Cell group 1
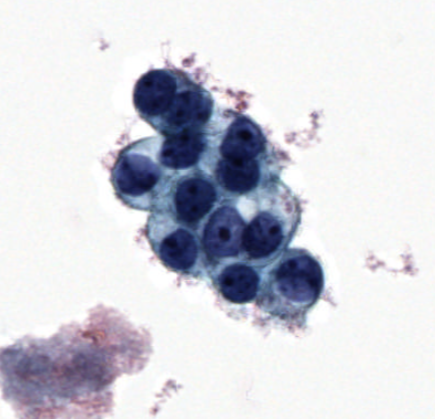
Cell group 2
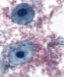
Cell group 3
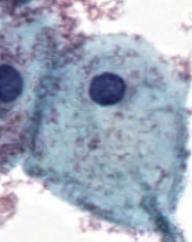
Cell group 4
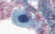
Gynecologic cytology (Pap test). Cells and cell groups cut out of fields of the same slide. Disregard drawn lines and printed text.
{"cell_group_1": "endocervical adenocarcinoma", "cell_group_2": "squamous metaplasia", "cell_group_3": "intermediate squamous cell(s)", "cell_group_4": "squamous metaplasia"}